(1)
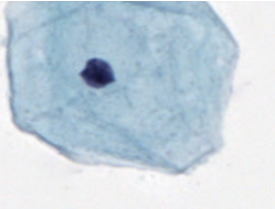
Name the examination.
Pap test, light microscopy.
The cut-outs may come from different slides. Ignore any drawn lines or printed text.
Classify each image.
Seen here: intermediate squamous cell(s) (category: normal cellular component).
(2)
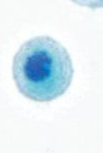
Parabasal cell(s). Category: normal cellular component.
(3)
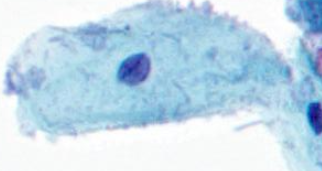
This shows Gardnerella vaginalis (shift in flora suggestive of bacterial vaginosis).
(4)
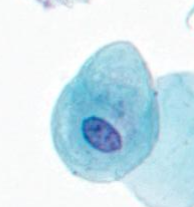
Interpretation: squamous metaplasia.